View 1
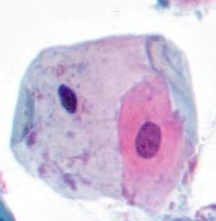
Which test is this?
Cervical cytology, Papanicolaou stain.
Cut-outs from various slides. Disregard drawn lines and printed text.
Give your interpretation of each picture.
This shows superficial squamous cell(s).
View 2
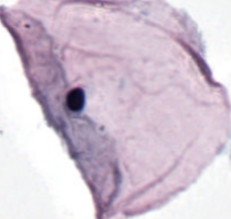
Read as superficial squamous cell(s).
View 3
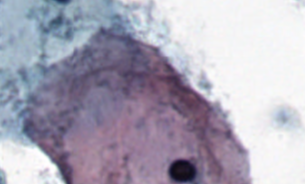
Read as superficial squamous cell(s).